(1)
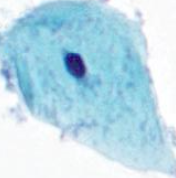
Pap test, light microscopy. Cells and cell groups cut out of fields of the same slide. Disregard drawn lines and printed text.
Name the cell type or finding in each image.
The finding here is superficial squamous cell(s).
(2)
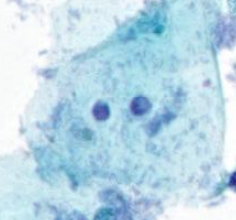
Read as Gardnerella vaginalis.
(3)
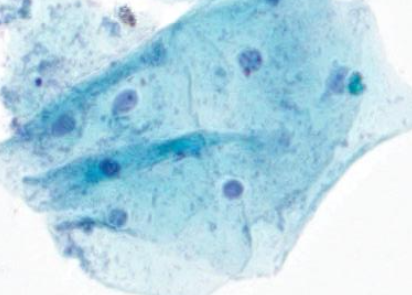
Superficial squamous cell(s).